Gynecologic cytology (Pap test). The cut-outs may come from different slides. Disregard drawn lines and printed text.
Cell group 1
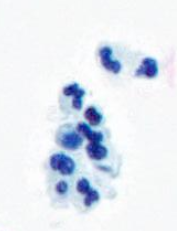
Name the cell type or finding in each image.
Interpretation: neutrophil(s).
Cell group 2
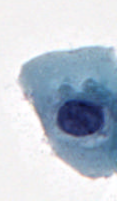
ASC-US. Category: epithelial cell abnormality, squamous.
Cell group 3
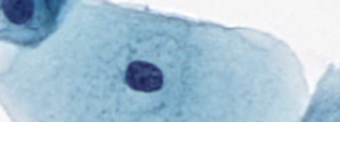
This shows intermediate squamous cell(s).
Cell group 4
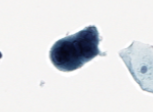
Read as cell(s) infected with herpes simplex virus (HSV).
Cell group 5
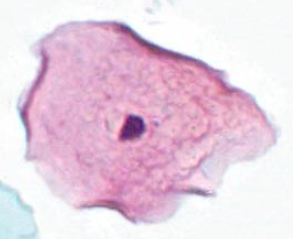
Interpretation: superficial squamous cell(s).
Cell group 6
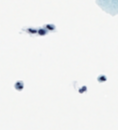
Read as neutrophil(s).